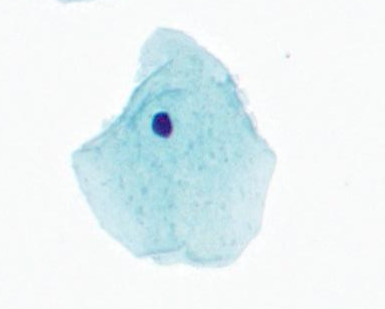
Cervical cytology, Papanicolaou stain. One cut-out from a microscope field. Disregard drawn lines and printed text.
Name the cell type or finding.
Read as intermediate squamous cell(s).